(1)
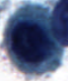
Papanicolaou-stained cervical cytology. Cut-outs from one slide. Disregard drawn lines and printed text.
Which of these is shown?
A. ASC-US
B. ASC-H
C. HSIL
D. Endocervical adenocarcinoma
B. ASC-H
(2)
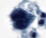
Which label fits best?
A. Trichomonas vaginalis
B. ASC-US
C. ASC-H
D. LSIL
C. ASC-H
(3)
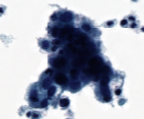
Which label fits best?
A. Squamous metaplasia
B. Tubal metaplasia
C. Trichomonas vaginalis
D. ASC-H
D. ASC-H